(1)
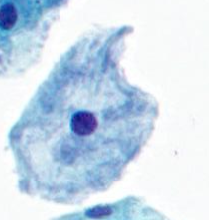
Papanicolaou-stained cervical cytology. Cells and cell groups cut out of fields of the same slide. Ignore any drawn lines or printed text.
Finding: Gardnerella vaginalis
Category: organism
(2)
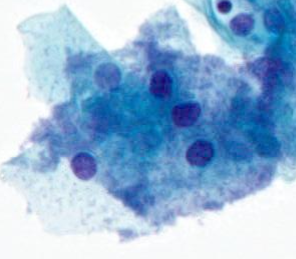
Finding: Gardnerella vaginalis
Category: organism
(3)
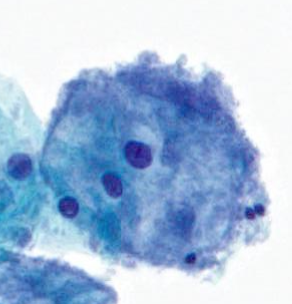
Finding: Gardnerella vaginalis
Category: organism
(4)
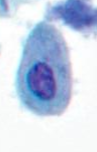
Finding: squamous metaplasia
Category: non-neoplastic finding
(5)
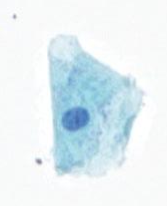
Finding: intermediate squamous cell(s)
Category: normal cellular component